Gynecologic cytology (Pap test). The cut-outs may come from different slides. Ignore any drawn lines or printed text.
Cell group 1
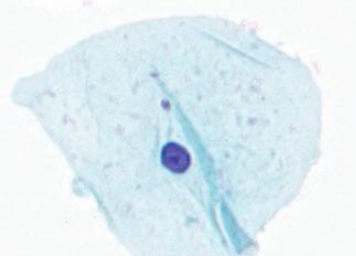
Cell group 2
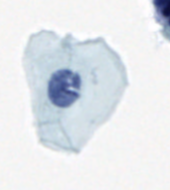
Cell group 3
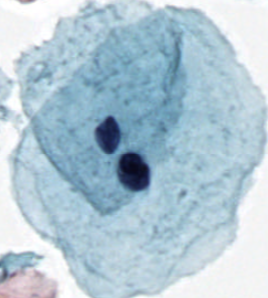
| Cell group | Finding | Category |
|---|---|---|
| 1 | superficial squamous cell(s) | normal cellular component |
| 2 | intermediate squamous cell(s) | normal cellular component |
| 3 | intermediate squamous cell(s) | normal cellular component |